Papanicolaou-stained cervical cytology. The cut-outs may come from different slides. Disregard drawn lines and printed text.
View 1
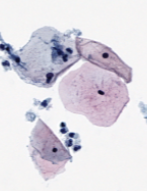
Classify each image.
Superficial squamous cell(s). Category: normal cellular component.
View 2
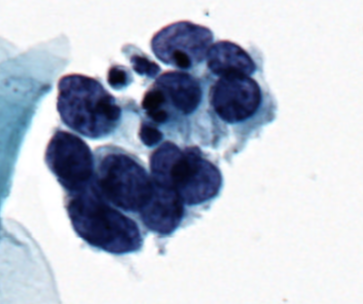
Endocervical adenocarcinoma. Category: epithelial cell abnormality, glandular.
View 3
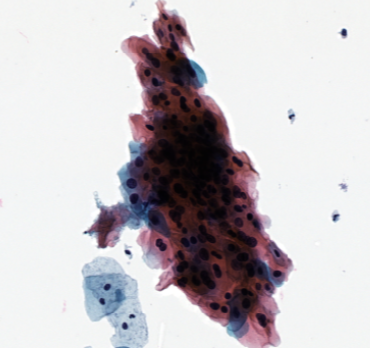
ASC-US.
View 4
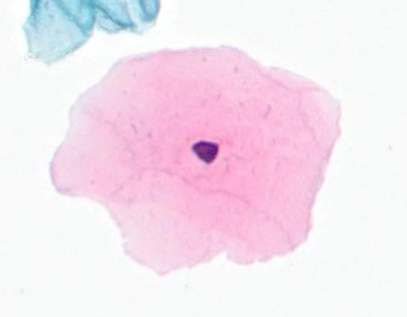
The finding here is superficial squamous cell(s).
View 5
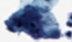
Interpretation: Gardnerella vaginalis (shift in flora suggestive of bacterial vaginosis).
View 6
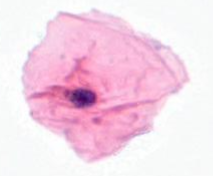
This shows superficial squamous cell(s).